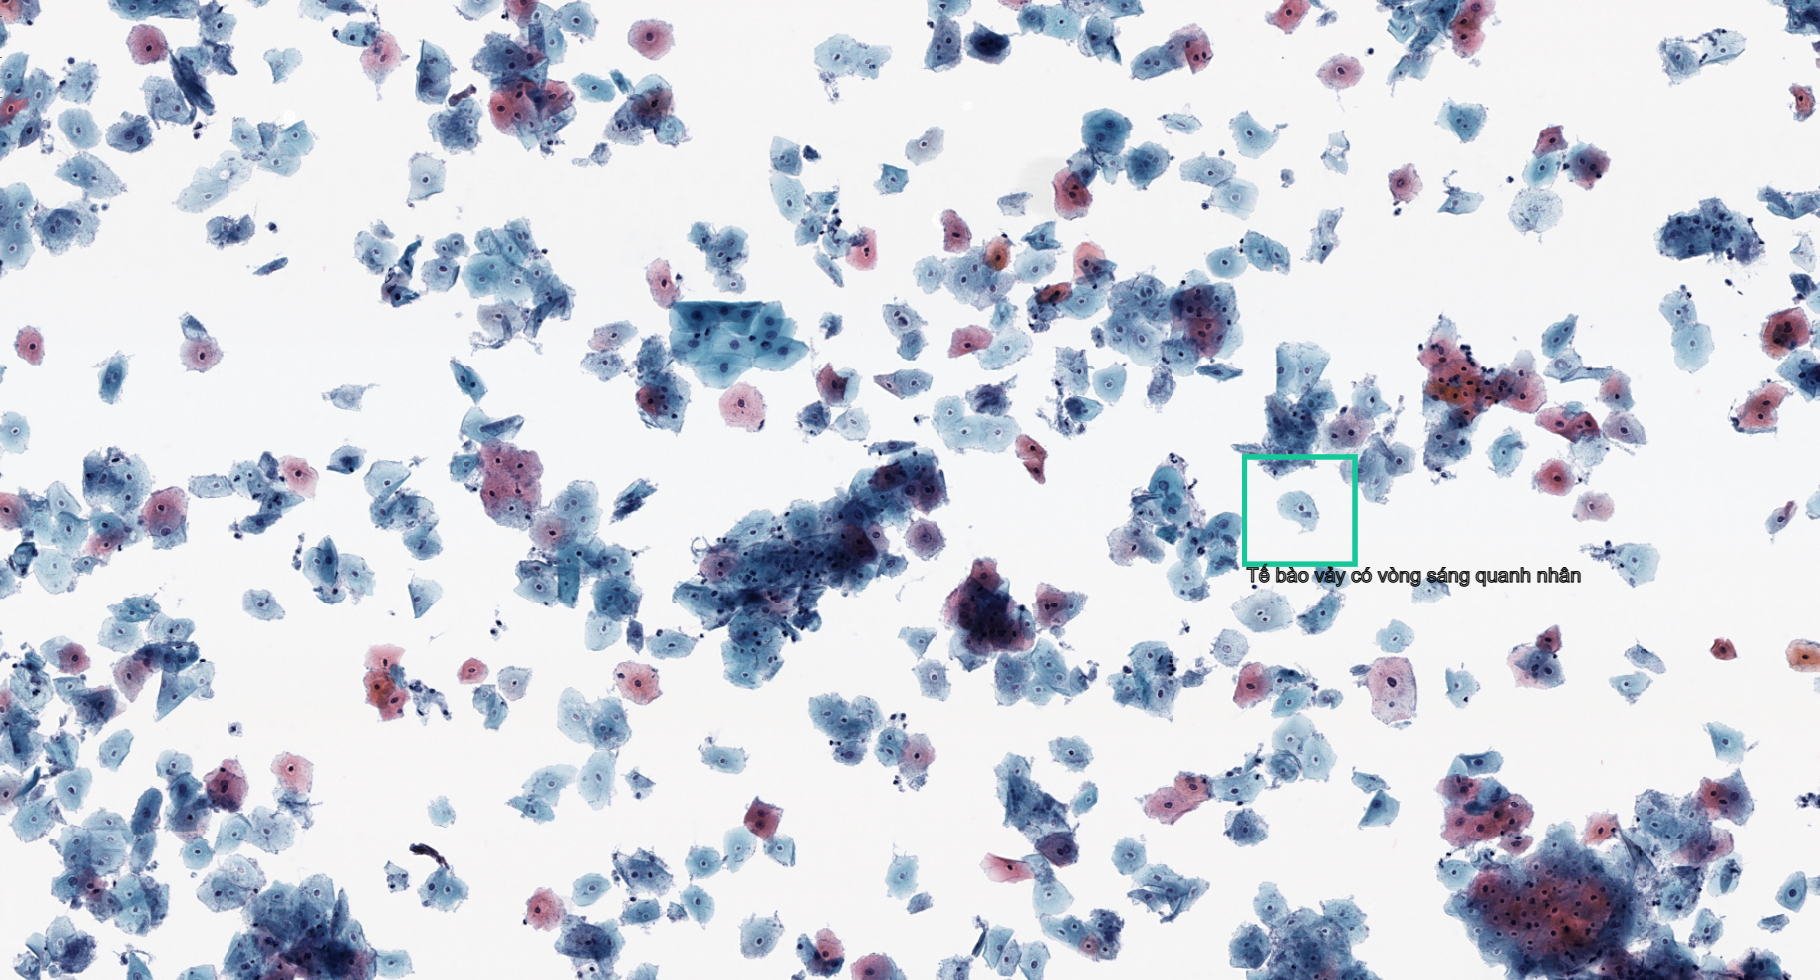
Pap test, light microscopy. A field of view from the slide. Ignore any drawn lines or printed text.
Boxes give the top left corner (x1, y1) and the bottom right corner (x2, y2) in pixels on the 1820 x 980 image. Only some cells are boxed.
Squamous cell(s) with a perinuclear halo at x1=122, y1=276, x2=293, y2=429
Squamous cell(s) with a perinuclear halo at x1=835, y1=69, x2=1009, y2=223
Squamous cell(s) with a perinuclear halo at x1=874, y1=627, x2=995, y2=735
Squamous cell(s) with a perinuclear halo at x1=1245, y1=457, x2=1355, y2=564
Squamous cell(s) with a perinuclear halo at x1=1316, y1=615, x2=1473, y2=758